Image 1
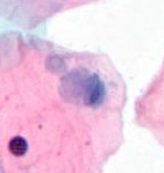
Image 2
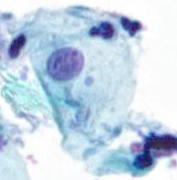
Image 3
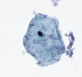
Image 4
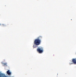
Cervical cytology, Papanicolaou stain.
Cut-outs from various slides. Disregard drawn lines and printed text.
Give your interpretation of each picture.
Image 1: Trichomonas vaginalis
Image 2: intermediate squamous cell(s)
Image 3: Gardnerella vaginalis (shift in flora suggestive of bacterial vaginosis)
Image 4: neutrophil(s)